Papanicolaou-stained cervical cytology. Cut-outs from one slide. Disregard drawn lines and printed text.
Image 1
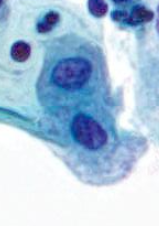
Finding: ASC-H
Category: epithelial cell abnormality, squamous
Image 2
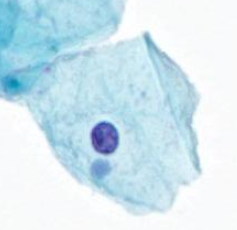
Finding: intermediate squamous cell(s)
Category: normal cellular component
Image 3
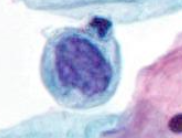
Finding: HSIL
Category: epithelial cell abnormality, squamous
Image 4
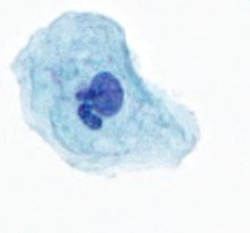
Finding: intermediate squamous cell(s)
Category: normal cellular component